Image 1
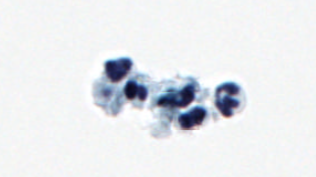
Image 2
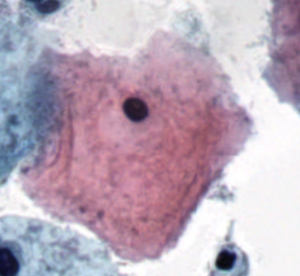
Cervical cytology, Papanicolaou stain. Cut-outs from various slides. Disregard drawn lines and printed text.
{"image_1": "neutrophil(s)", "image_2": "superficial squamous cell(s)"}